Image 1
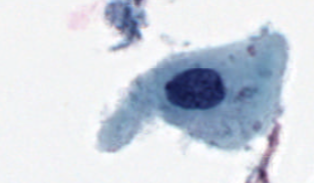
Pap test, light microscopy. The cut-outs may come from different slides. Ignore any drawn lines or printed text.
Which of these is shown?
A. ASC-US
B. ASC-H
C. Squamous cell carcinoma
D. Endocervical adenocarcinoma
A. ASC-US
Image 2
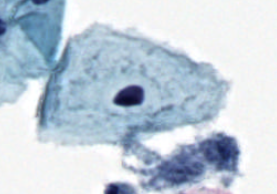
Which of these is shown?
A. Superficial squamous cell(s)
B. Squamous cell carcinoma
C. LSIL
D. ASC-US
A. Superficial squamous cell(s)
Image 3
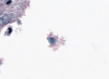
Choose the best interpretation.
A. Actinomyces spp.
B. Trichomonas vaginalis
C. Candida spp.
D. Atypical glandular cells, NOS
B. Trichomonas vaginalis